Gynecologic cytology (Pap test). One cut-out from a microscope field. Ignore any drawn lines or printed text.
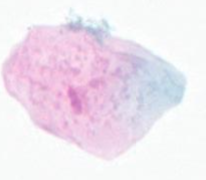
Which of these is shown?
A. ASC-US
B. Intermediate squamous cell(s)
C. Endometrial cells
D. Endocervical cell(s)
B. Intermediate squamous cell(s)